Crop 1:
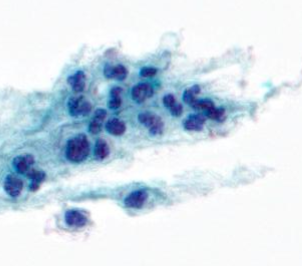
Papanicolaou-stained cervical cytology.
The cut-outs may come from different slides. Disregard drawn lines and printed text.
The finding here is ASC-H.
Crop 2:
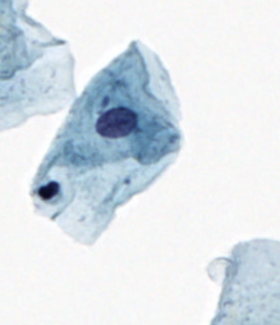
The finding here is intermediate squamous cell(s).
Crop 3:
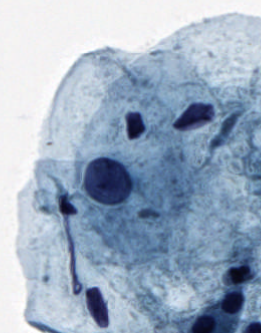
This shows intermediate squamous cell(s).
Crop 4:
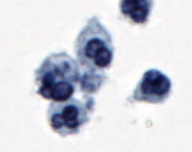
The finding here is neutrophil(s).
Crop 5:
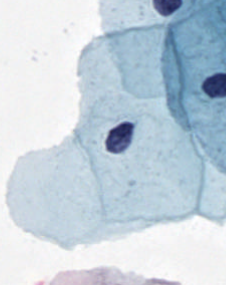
Interpretation: intermediate squamous cell(s).